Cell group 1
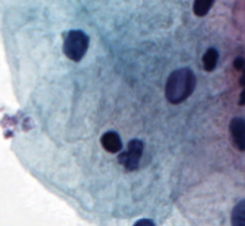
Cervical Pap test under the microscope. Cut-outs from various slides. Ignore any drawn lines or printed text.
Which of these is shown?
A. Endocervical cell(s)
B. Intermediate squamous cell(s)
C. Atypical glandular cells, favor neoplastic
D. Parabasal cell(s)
B. Intermediate squamous cell(s)
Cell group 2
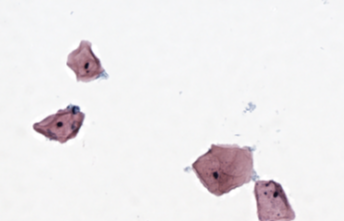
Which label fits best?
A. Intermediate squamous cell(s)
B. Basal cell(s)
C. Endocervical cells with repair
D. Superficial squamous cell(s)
D. Superficial squamous cell(s)